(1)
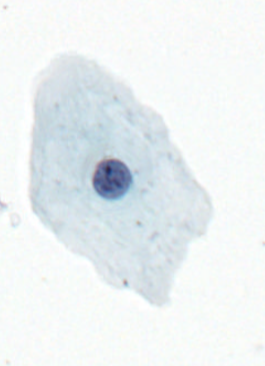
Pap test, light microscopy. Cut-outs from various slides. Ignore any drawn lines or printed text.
Seen here: intermediate squamous cell(s) (category: normal cellular component).
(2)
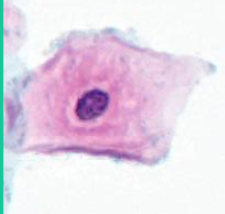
Seen here: ASC-US (category: epithelial cell abnormality, squamous).
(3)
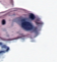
Interpretation: endocervical cell(s).
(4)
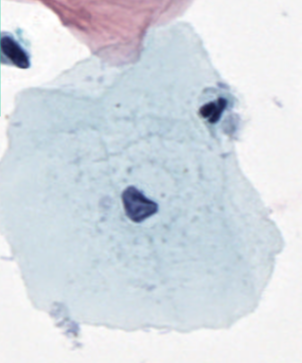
Seen here: intermediate squamous cell(s) (category: normal cellular component).